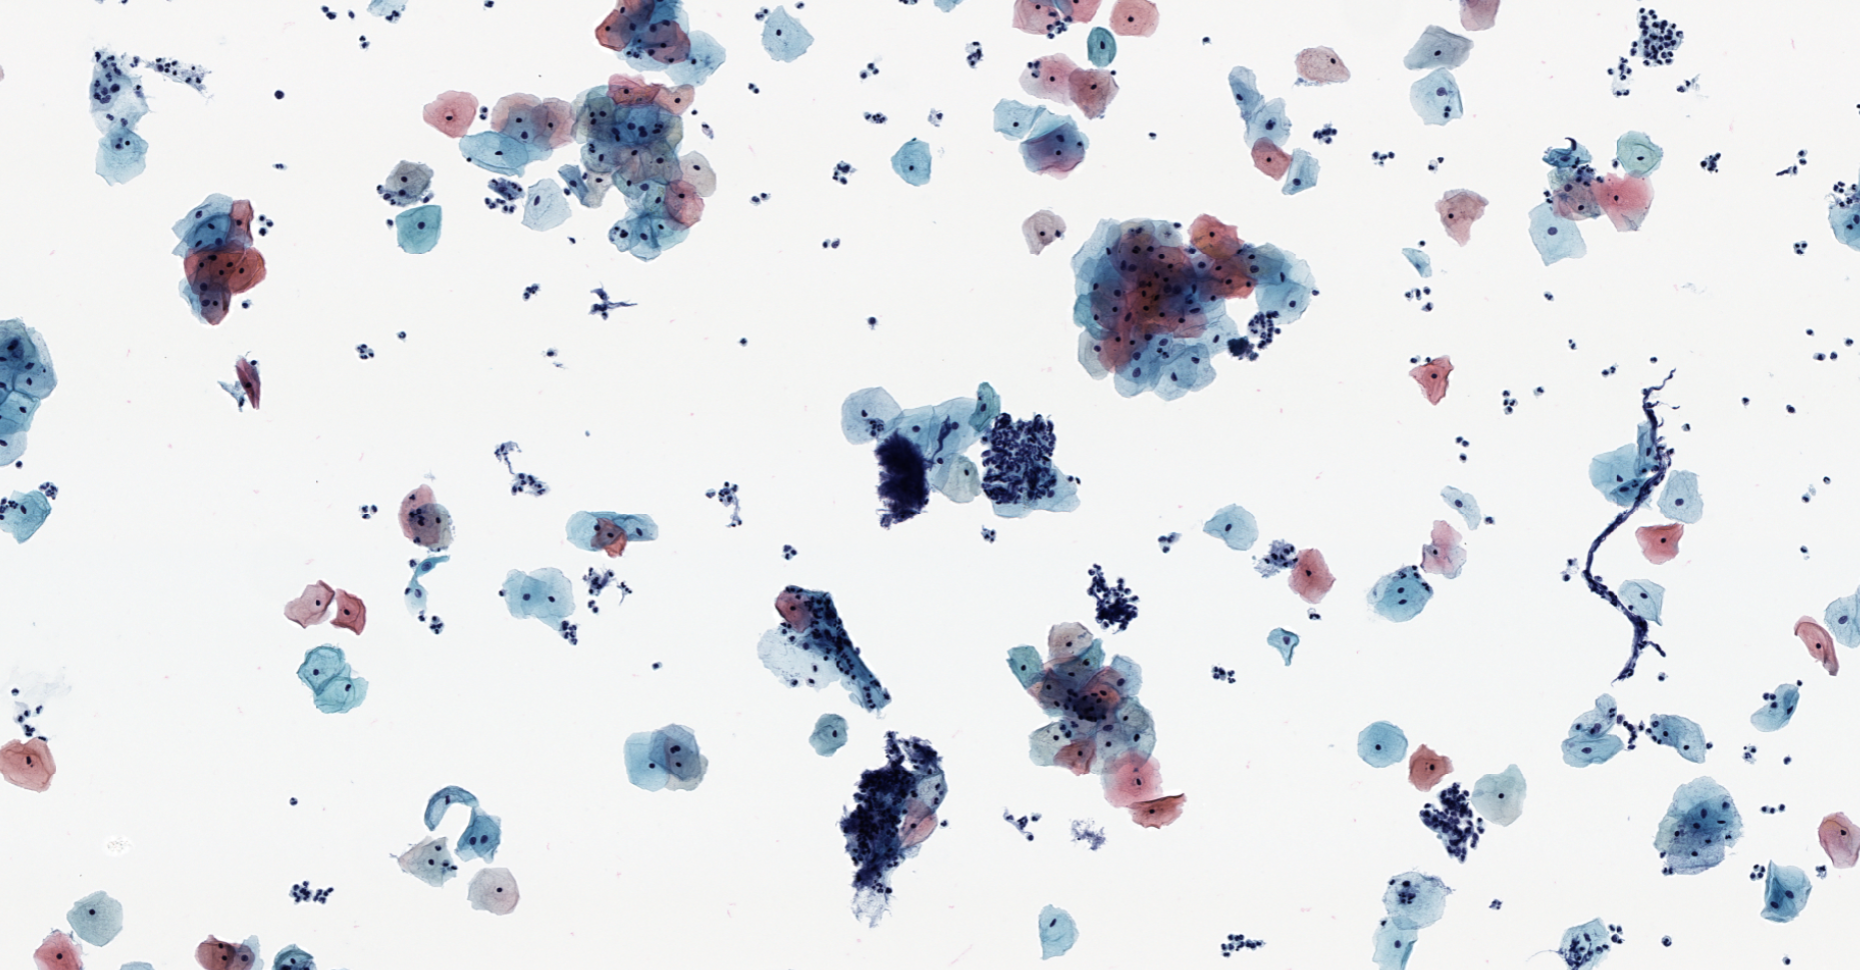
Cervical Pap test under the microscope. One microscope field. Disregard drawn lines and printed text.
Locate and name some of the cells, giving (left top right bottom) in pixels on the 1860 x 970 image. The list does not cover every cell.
1. Actinomyces spp.: (813 416 968 549)